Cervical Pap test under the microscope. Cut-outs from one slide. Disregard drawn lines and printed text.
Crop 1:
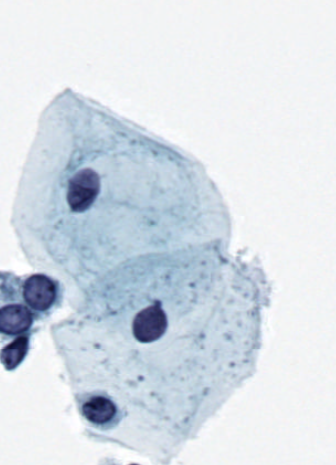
Finding: intermediate squamous cell(s)
Category: normal cellular component
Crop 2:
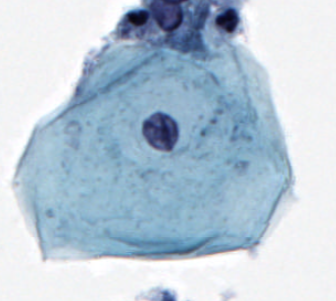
Finding: intermediate squamous cell(s)
Category: normal cellular component
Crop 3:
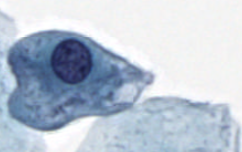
Finding: ASC-US
Category: epithelial cell abnormality, squamous